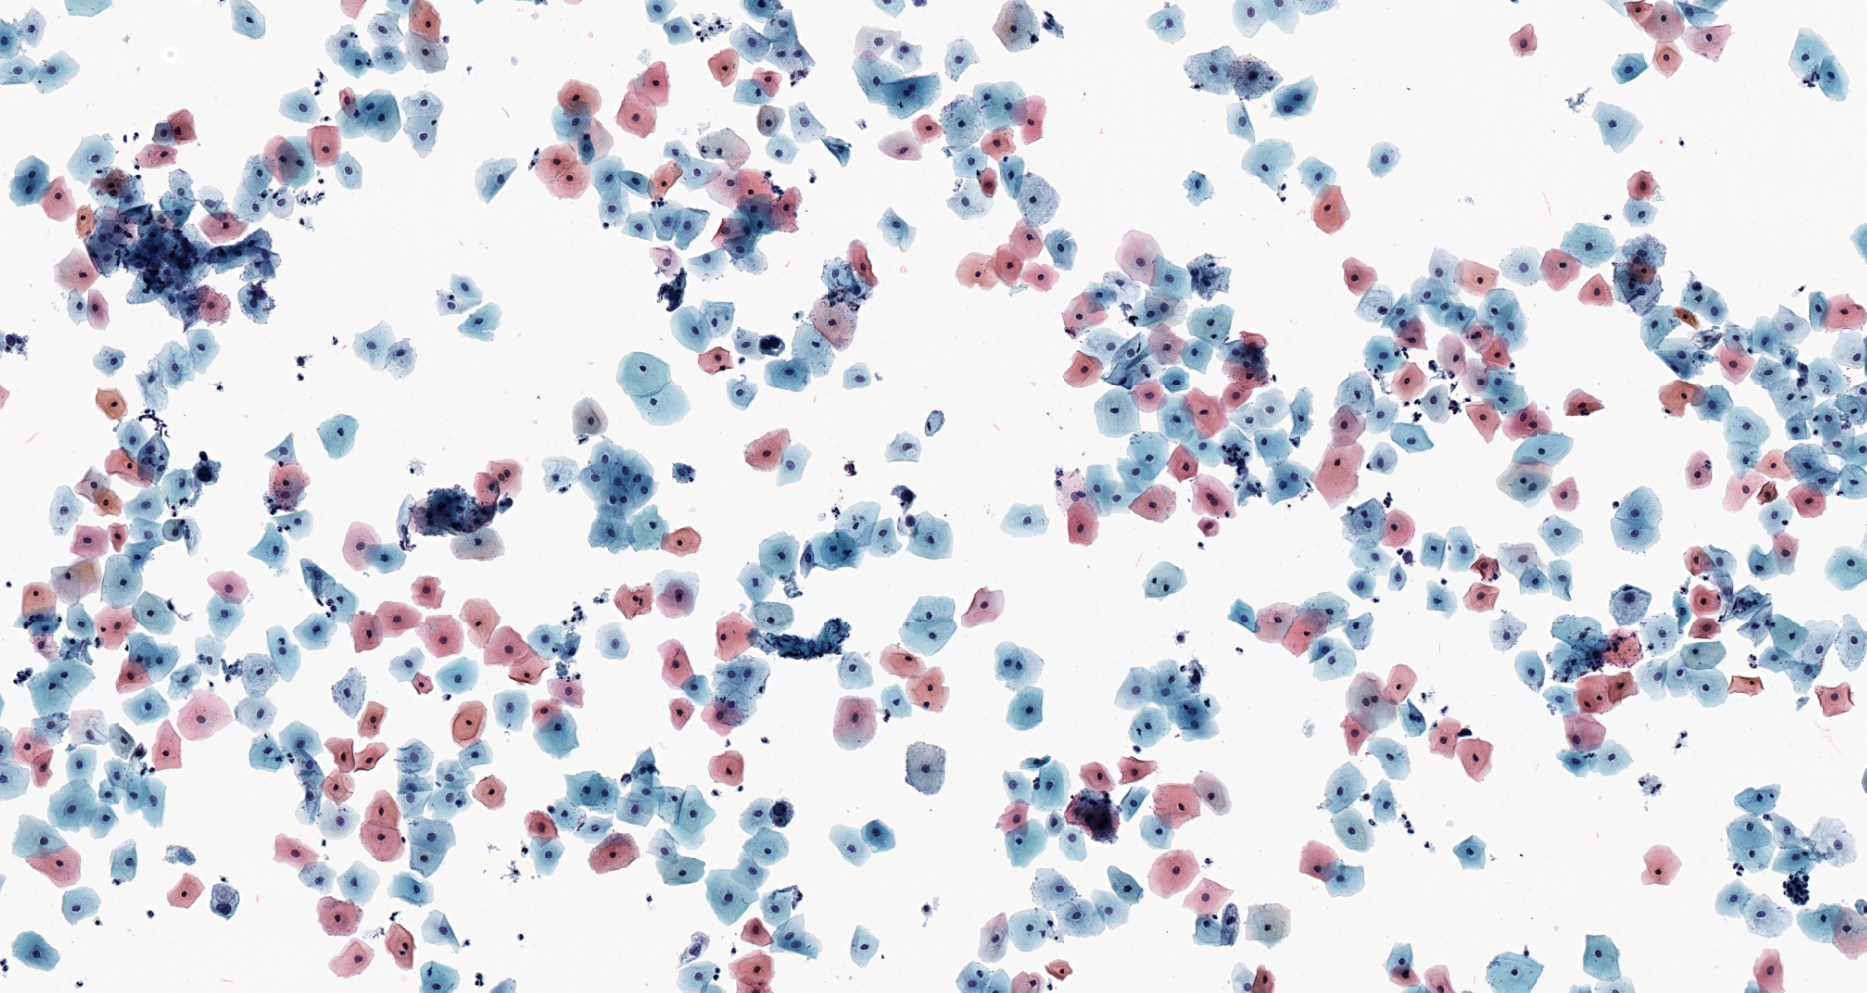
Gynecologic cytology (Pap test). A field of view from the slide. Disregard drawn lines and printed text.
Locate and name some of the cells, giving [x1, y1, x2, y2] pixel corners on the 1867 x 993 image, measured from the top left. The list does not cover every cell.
- [564, 426, 674, 558]: intermediate squamous cell(s)
- [1777, 865, 1817, 913]: endocervical cell(s)